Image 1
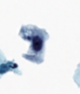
Cervical cytology, Papanicolaou stain.
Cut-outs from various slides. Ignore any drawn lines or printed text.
Finding: low-grade squamous intraepithelial lesion (LSIL)
Category: epithelial cell abnormality, squamous
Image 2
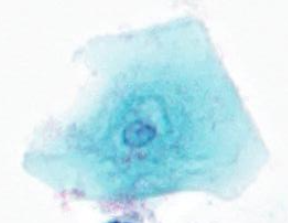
Finding: intermediate squamous cell(s)
Category: normal cellular component